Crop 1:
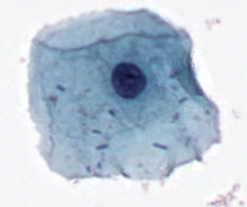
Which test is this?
Gynecologic cytology (Pap test).
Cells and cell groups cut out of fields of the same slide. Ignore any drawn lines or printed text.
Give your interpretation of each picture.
The finding here is intermediate squamous cell(s).
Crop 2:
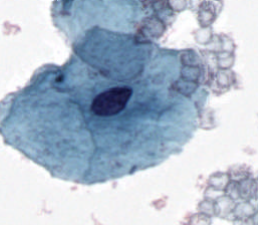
The finding here is intermediate squamous cell(s).
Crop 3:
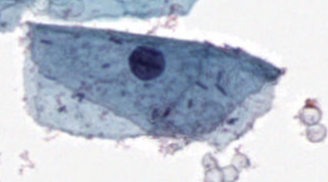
Intermediate squamous cell(s). Category: normal cellular component.
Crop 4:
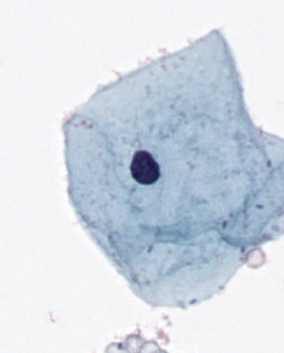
Interpretation: intermediate squamous cell(s).
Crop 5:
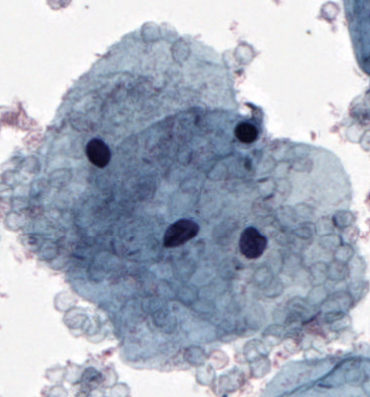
Interpretation: intermediate squamous cell(s).